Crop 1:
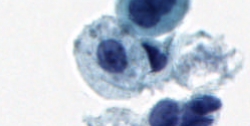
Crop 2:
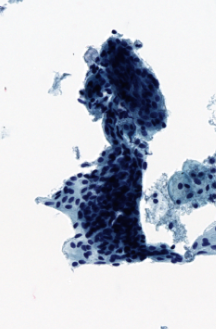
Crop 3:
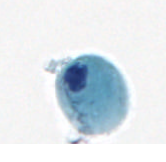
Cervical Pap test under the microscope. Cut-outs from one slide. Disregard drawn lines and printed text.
Crop 1: parabasal cell(s)
Crop 2: parabasal cell(s)
Crop 3: parabasal cell(s)